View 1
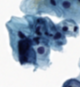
Cervical Pap test under the microscope.
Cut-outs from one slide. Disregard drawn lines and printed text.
{"finding": "ASC-US", "category": "epithelial cell abnormality, squamous"}
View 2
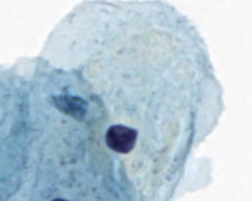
{"finding": "intermediate squamous cell(s)", "category": "normal cellular component"}
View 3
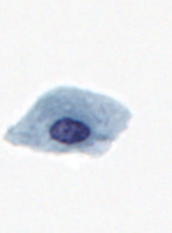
{"finding": "squamous metaplasia", "category": "non-neoplastic finding"}
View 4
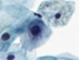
{"finding": "ASC-US", "category": "epithelial cell abnormality, squamous"}
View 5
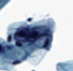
{"finding": "ASC-US", "category": "epithelial cell abnormality, squamous"}